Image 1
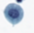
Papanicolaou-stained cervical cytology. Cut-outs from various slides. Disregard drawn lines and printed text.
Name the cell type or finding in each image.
Interpretation: squamous metaplasia.
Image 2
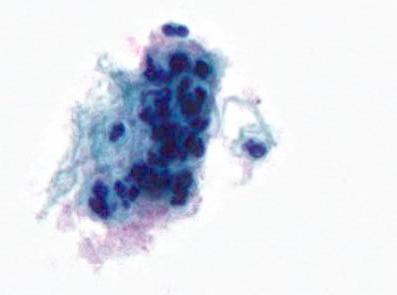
Read as polymorphonuclear neutrophil(s).
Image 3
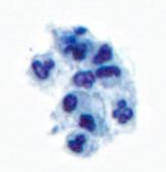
Polymorphonuclear neutrophil(s).
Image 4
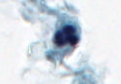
Polymorphonuclear neutrophil(s).
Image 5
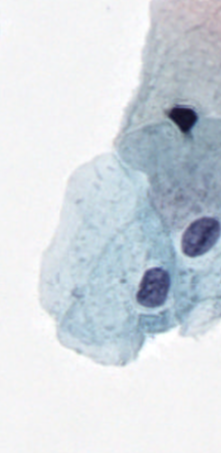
The finding here is intermediate squamous cell(s).
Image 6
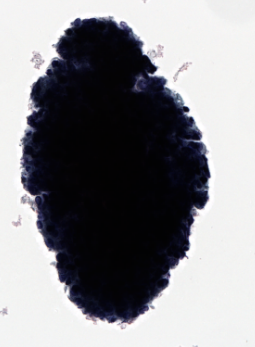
High-grade squamous intraepithelial lesion (HSIL). Category: epithelial cell abnormality, squamous.